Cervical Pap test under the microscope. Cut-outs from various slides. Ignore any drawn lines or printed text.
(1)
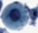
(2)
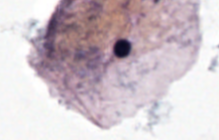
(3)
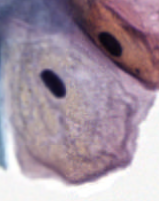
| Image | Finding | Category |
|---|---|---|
| 1 | parabasal cell(s) | normal cellular component |
| 2 | superficial squamous cell(s) | normal cellular component |
| 3 | superficial squamous cell(s) | normal cellular component |